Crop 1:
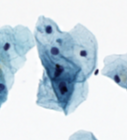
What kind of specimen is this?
Papanicolaou-stained cervical cytology.
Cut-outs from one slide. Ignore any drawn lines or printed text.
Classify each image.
Intermediate squamous cell(s). Category: normal cellular component.
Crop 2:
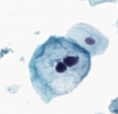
Interpretation: LSIL.